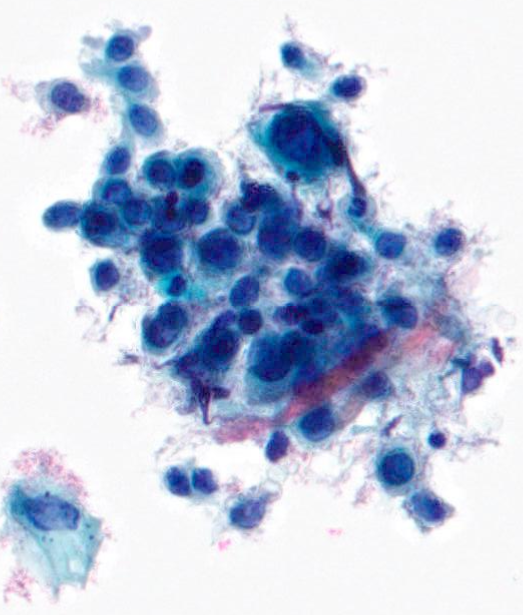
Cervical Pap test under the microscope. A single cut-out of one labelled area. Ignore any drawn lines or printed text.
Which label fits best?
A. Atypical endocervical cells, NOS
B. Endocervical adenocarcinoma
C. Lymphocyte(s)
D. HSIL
D. HSIL